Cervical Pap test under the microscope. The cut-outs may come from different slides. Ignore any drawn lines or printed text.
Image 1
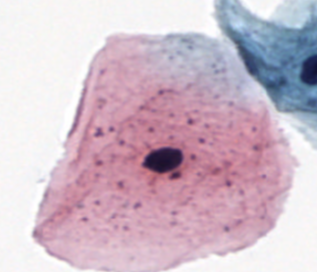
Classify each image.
This shows superficial squamous cell(s).
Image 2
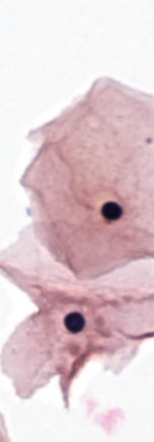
Interpretation: superficial squamous cell(s).
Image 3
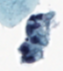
Endocervical glandular cell(s).
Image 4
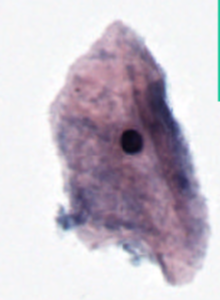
The finding here is superficial squamous cell(s).